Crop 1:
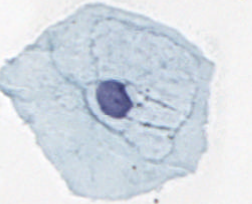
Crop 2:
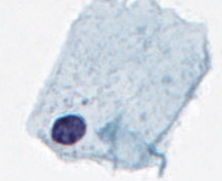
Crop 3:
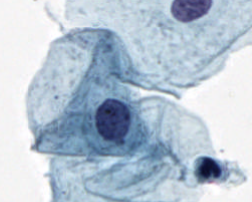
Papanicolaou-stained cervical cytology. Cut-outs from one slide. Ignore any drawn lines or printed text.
Crop 1: intermediate squamous cell(s)
Crop 2: intermediate squamous cell(s)
Crop 3: intermediate squamous cell(s)